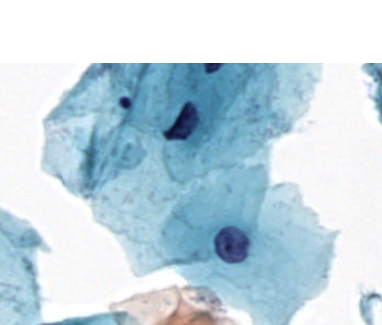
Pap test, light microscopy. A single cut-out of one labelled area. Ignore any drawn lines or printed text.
The finding here is intermediate squamous cell(s).